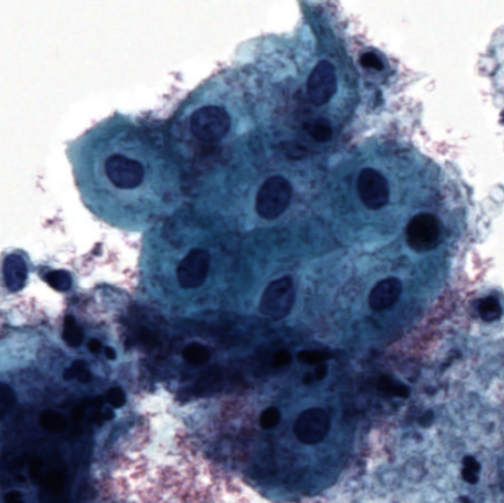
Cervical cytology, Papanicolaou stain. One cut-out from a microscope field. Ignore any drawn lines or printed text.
{"finding": "intermediate squamous cell(s)", "category": "normal cellular component"}